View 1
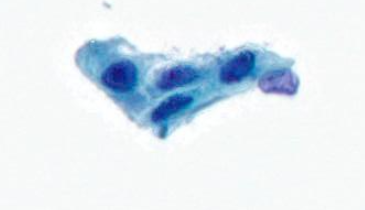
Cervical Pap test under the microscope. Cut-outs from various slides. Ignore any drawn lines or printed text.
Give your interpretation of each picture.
Squamous metaplasia. Category: non-neoplastic finding.
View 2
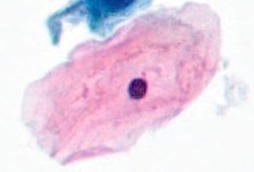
The finding here is superficial squamous cell(s).
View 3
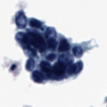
The finding here is HSIL.